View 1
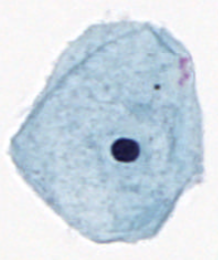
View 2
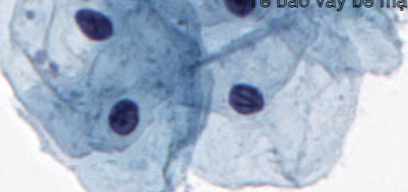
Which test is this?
Cervical cytology, Papanicolaou stain.
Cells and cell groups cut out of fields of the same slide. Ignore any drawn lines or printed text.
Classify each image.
View 1: superficial squamous cell(s)
View 2: intermediate squamous cell(s)